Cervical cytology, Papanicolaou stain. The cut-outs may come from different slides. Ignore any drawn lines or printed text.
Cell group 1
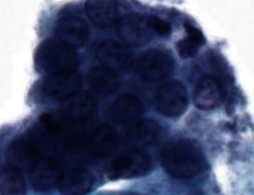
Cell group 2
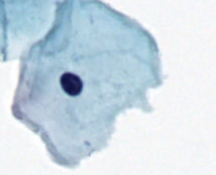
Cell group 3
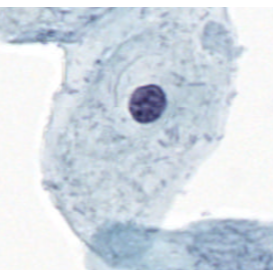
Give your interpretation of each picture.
Cell group 1: endocervical cell(s)
Cell group 2: superficial squamous cell(s)
Cell group 3: intermediate squamous cell(s)